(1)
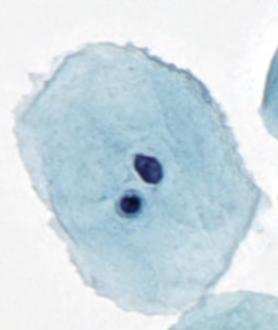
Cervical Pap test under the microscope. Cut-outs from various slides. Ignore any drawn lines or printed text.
Superficial squamous cell(s).
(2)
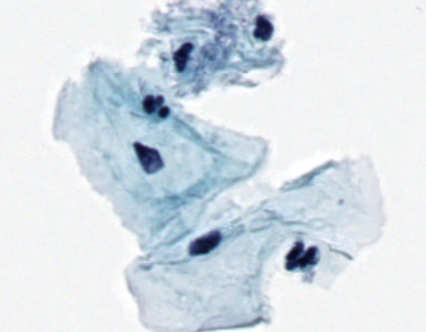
Seen here: superficial squamous cell(s) (category: normal cellular component).
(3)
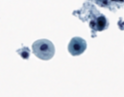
Seen here: squamous metaplasia (category: non-neoplastic finding).
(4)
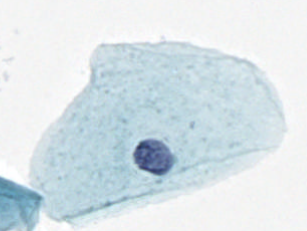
This shows intermediate squamous cell(s).
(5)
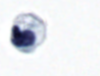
Polymorphonuclear neutrophil(s).